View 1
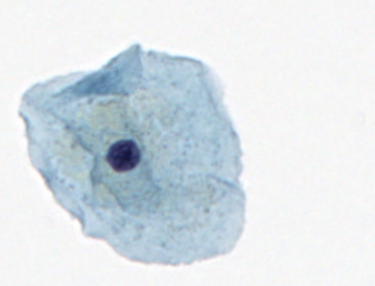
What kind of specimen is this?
Gynecologic cytology (Pap test).
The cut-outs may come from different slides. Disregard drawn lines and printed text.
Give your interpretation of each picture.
The finding here is intermediate squamous cell(s).
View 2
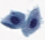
Squamous metaplasia.
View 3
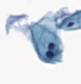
Interpretation: intermediate squamous cell(s).
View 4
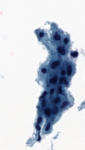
Parabasal cell(s).